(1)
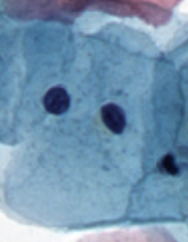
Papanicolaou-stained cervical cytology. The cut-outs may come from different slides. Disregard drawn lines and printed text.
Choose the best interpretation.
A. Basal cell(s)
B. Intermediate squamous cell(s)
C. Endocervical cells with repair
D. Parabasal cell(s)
B. Intermediate squamous cell(s)
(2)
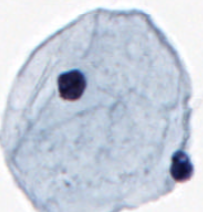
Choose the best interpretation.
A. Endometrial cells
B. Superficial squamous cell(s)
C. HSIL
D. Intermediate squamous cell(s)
D. Intermediate squamous cell(s)
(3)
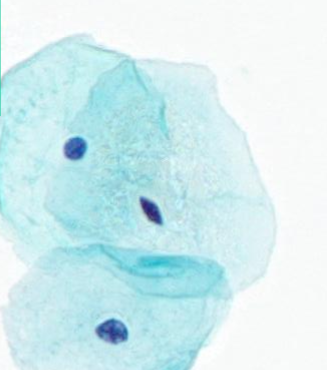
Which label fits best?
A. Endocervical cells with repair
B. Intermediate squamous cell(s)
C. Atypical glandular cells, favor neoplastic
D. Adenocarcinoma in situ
B. Intermediate squamous cell(s)